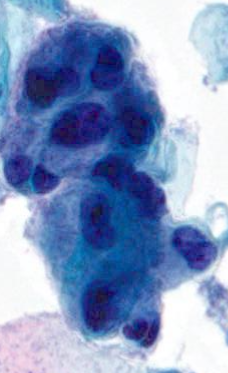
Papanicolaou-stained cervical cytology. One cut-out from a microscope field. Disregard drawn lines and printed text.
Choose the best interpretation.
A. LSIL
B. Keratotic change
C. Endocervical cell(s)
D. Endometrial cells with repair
C. Endocervical cell(s)